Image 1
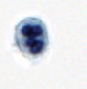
Papanicolaou-stained cervical cytology.
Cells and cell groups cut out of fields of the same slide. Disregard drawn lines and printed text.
Finding: neutrophil(s)
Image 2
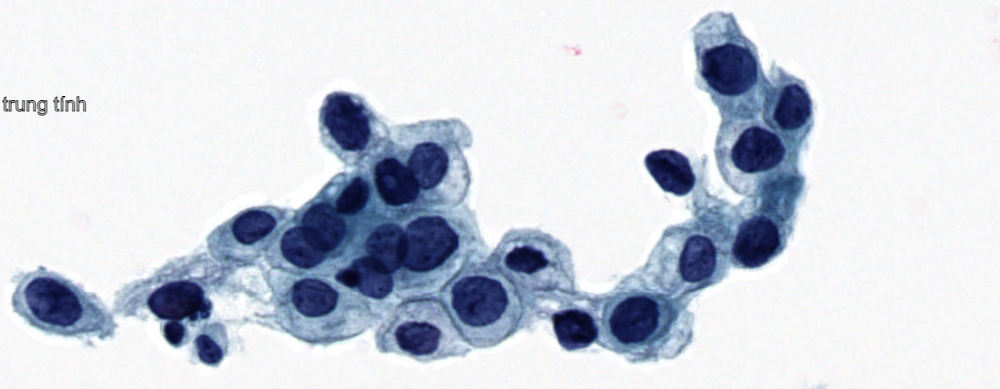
Finding: low-grade squamous intraepithelial lesion (LSIL)
Category: epithelial cell abnormality, squamous
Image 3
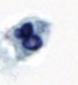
Finding: neutrophil(s)
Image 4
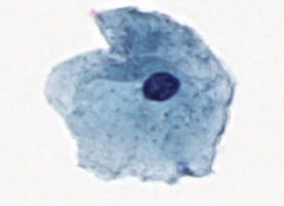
Finding: intermediate squamous cell(s)
Category: normal cellular component
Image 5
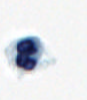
Finding: neutrophil(s)
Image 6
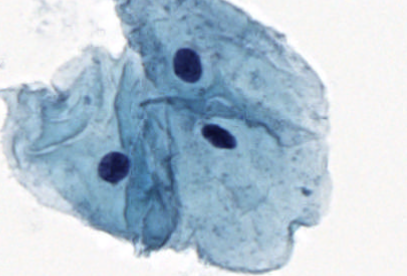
Finding: intermediate squamous cell(s)
Category: normal cellular component